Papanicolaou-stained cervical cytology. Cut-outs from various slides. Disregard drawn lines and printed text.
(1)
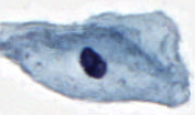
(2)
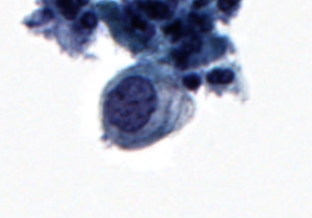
Image 1: intermediate squamous cell(s)
Image 2: high-grade squamous intraepithelial lesion (HSIL)